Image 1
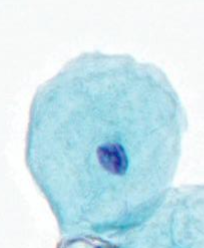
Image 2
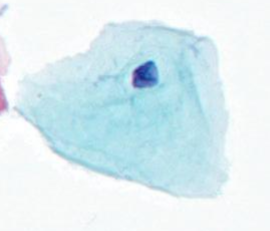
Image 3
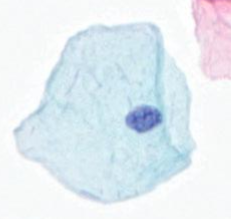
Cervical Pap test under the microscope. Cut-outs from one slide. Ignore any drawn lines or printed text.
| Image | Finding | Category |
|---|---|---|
| 1 | intermediate squamous cell(s) | normal cellular component |
| 2 | intermediate squamous cell(s) | normal cellular component |
| 3 | intermediate squamous cell(s) | normal cellular component |